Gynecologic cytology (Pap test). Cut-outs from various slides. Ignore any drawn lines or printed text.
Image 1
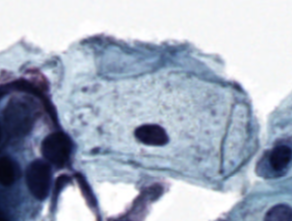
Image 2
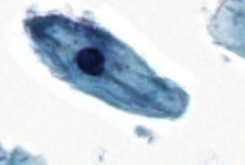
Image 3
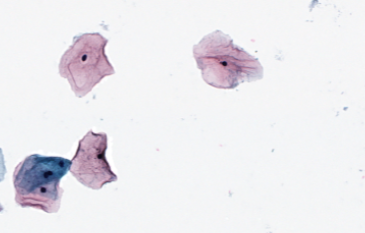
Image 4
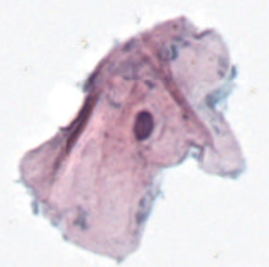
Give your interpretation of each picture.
Image 1: superficial squamous cell(s)
Image 2: squamous metaplasia
Image 3: superficial squamous cell(s)
Image 4: superficial squamous cell(s)